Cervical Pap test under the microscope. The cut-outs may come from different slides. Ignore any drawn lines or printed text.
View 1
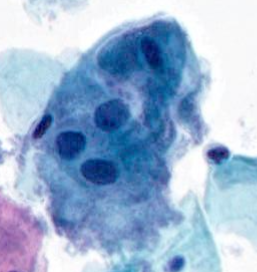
Interpretation: Gardnerella vaginalis (shift in flora suggestive of bacterial vaginosis).
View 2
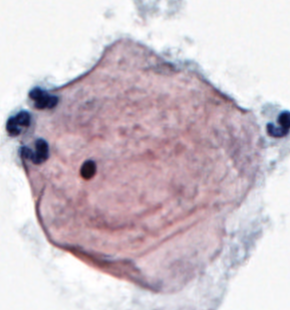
Interpretation: superficial squamous cell(s).
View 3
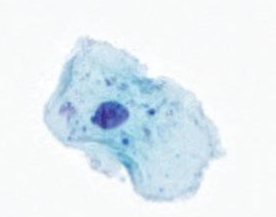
Intermediate squamous cell(s).
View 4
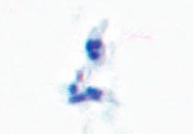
This shows polymorphonuclear neutrophil(s).
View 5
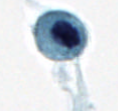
The finding here is parabasal cell(s).